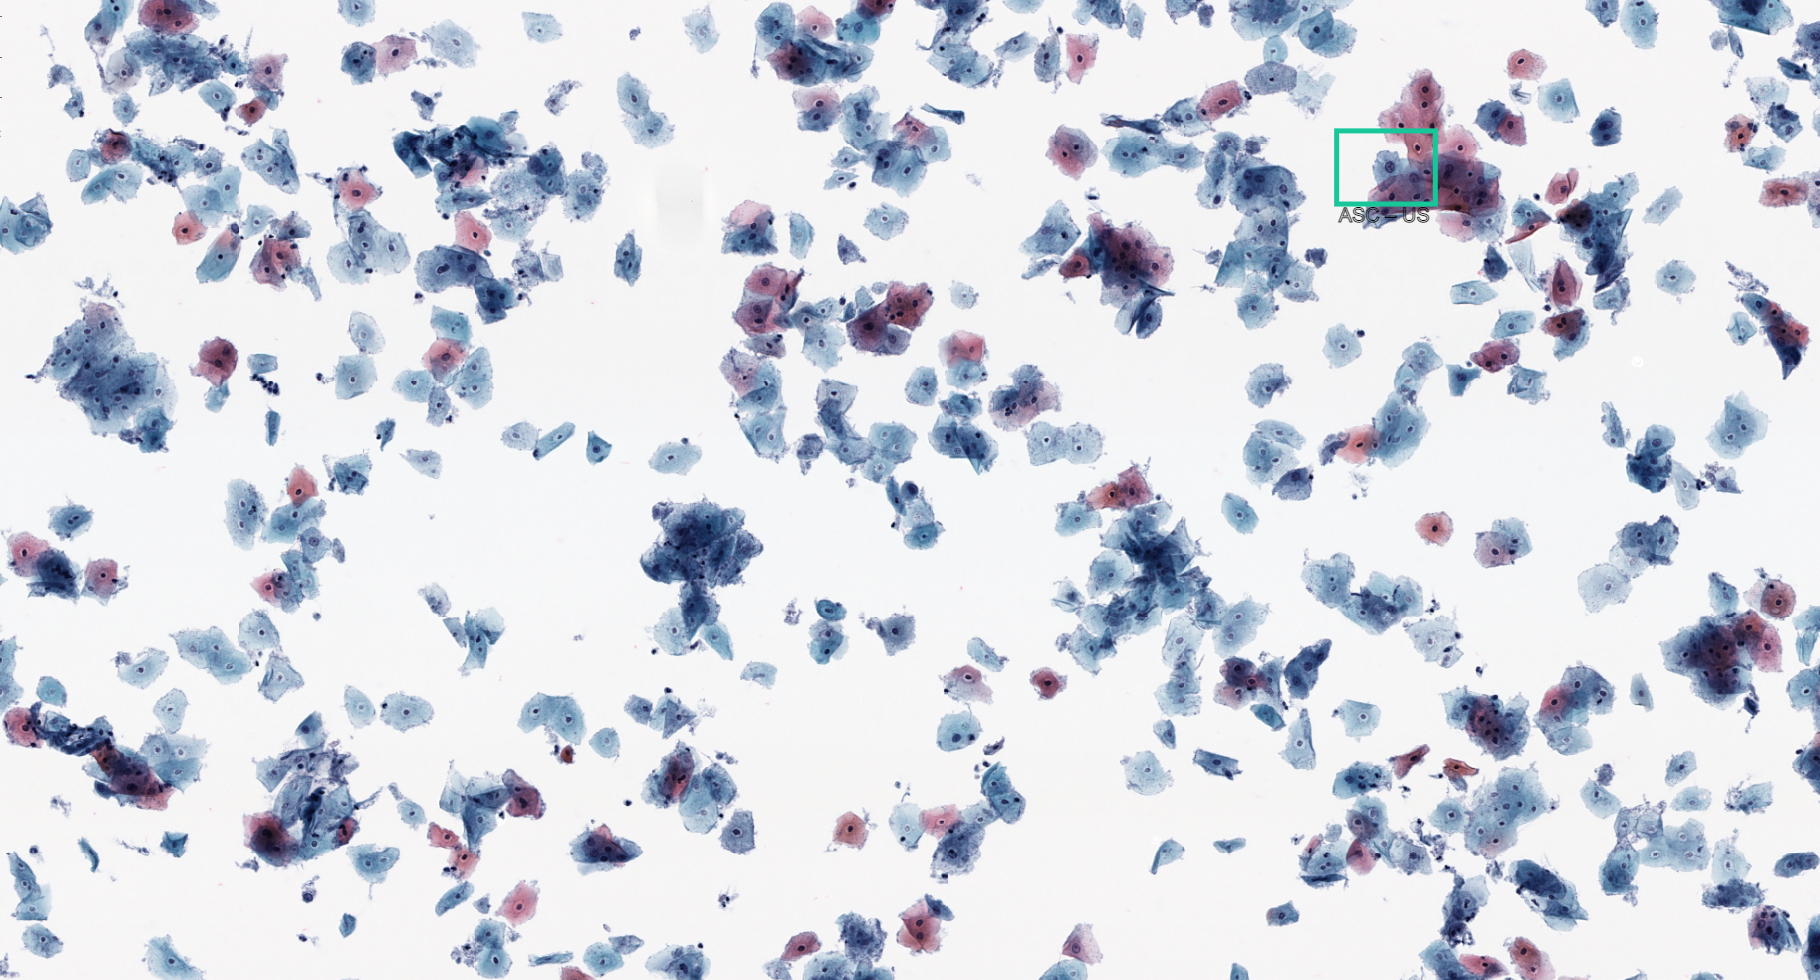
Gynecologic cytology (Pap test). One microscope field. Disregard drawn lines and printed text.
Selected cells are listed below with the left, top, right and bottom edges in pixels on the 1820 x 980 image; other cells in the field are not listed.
- left=473, top=634, right=635, bottom=784: squamous cell(s) with a perinuclear halo
- left=608, top=407, right=734, bottom=509: squamous cell(s) with a perinuclear halo
- left=1272, top=288, right=1414, bottom=407: squamous cell(s) with a perinuclear halo
- left=1299, top=663, right=1424, bottom=769: squamous cell(s) with a perinuclear halo
- left=1337, top=131, right=1435, bottom=204: atypical squamous cells of undetermined significance (ASC-US)